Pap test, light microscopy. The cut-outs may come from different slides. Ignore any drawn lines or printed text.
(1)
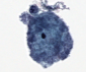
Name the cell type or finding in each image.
Shift in flora suggestive of bacterial vaginosis. Category: organism.
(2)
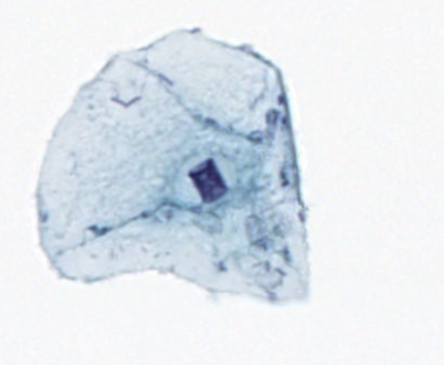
Intermediate squamous cell(s).
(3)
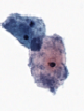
Read as shift in flora suggestive of bacterial vaginosis.
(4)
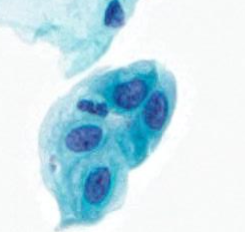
Squamous metaplasia.
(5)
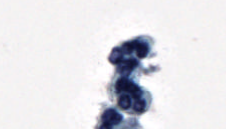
Read as polymorphonuclear neutrophil(s).
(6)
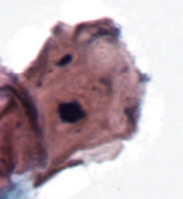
This shows superficial squamous cell(s).